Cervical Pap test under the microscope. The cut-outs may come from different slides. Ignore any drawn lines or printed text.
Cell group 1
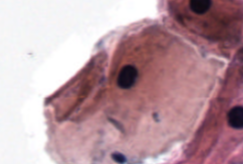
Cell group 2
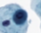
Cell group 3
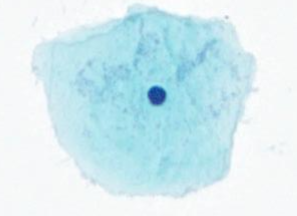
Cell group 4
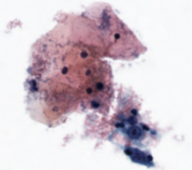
Cell group 1: superficial squamous cell(s)
Cell group 2: basal cell(s)
Cell group 3: superficial squamous cell(s)
Cell group 4: shift in flora suggestive of bacterial vaginosis